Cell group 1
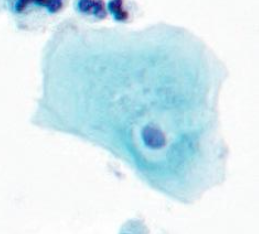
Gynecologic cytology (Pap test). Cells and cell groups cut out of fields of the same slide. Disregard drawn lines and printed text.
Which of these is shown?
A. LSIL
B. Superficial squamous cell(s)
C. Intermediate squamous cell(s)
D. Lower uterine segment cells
B. Superficial squamous cell(s)
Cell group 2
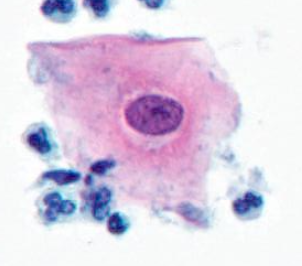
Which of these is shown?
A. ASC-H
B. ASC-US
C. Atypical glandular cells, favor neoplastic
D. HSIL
B. ASC-US
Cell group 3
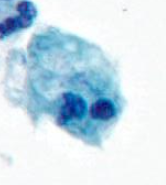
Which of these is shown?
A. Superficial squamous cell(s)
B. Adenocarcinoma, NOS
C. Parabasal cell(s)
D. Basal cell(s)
A. Superficial squamous cell(s)